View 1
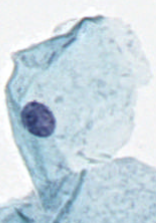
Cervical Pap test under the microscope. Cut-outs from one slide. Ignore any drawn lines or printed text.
Interpretation: intermediate squamous cell(s).
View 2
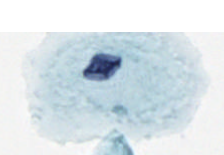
Seen here: intermediate squamous cell(s) (category: normal cellular component).
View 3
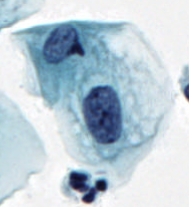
Seen here: intermediate squamous cell(s) (category: normal cellular component).